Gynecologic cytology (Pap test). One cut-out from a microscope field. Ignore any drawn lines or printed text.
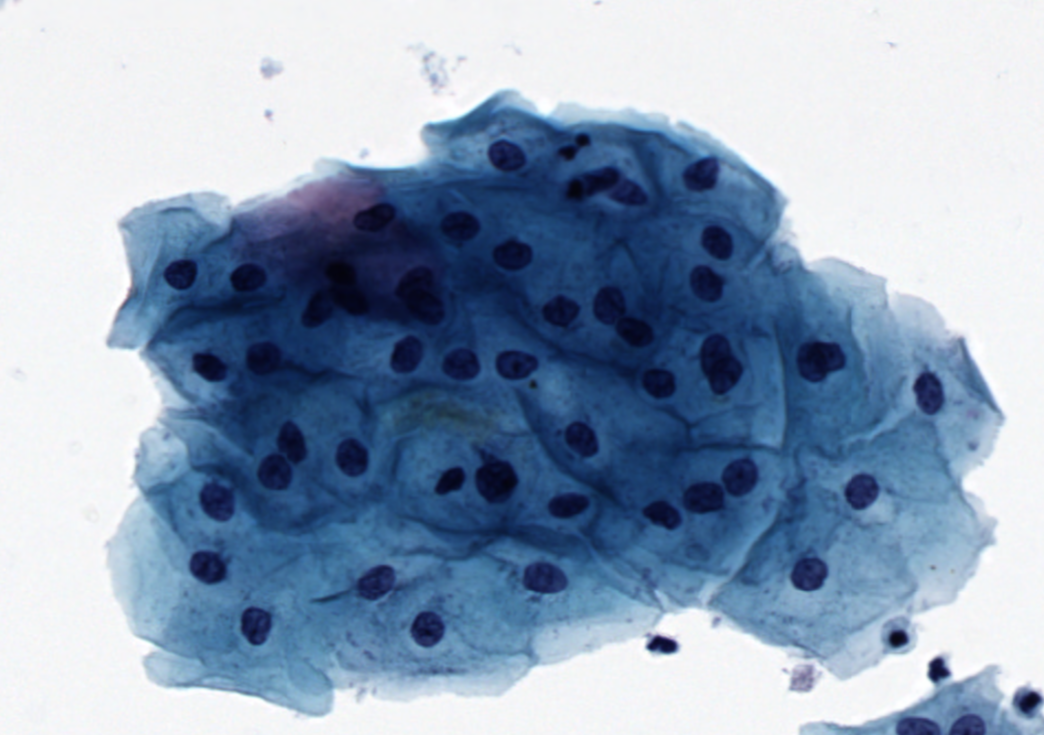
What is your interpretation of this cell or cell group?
Intermediate squamous cell(s).